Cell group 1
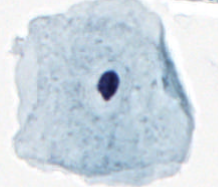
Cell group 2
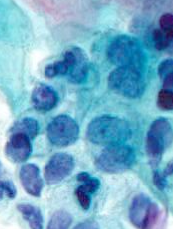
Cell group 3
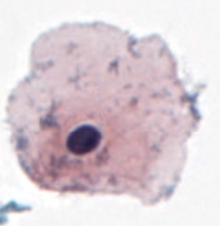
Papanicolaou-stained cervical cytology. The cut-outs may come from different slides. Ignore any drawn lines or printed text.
Cell group 1: superficial squamous cell(s)
Cell group 2: endocervical cell(s)
Cell group 3: superficial squamous cell(s)